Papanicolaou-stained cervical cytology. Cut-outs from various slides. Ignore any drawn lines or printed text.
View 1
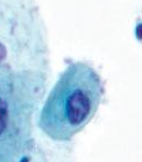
Finding: atypical squamous cells, cannot exclude HSIL (ASC-H)
Category: epithelial cell abnormality, squamous
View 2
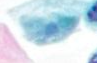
Finding: Trichomonas vaginalis
Category: organism
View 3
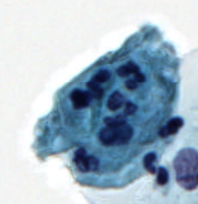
Finding: polymorphonuclear neutrophil(s)
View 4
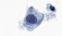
Finding: LSIL
Category: epithelial cell abnormality, squamous
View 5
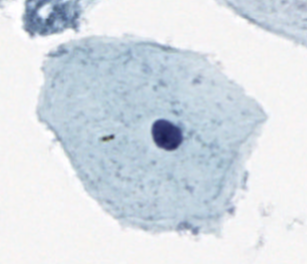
Finding: superficial squamous cell(s)
Category: normal cellular component